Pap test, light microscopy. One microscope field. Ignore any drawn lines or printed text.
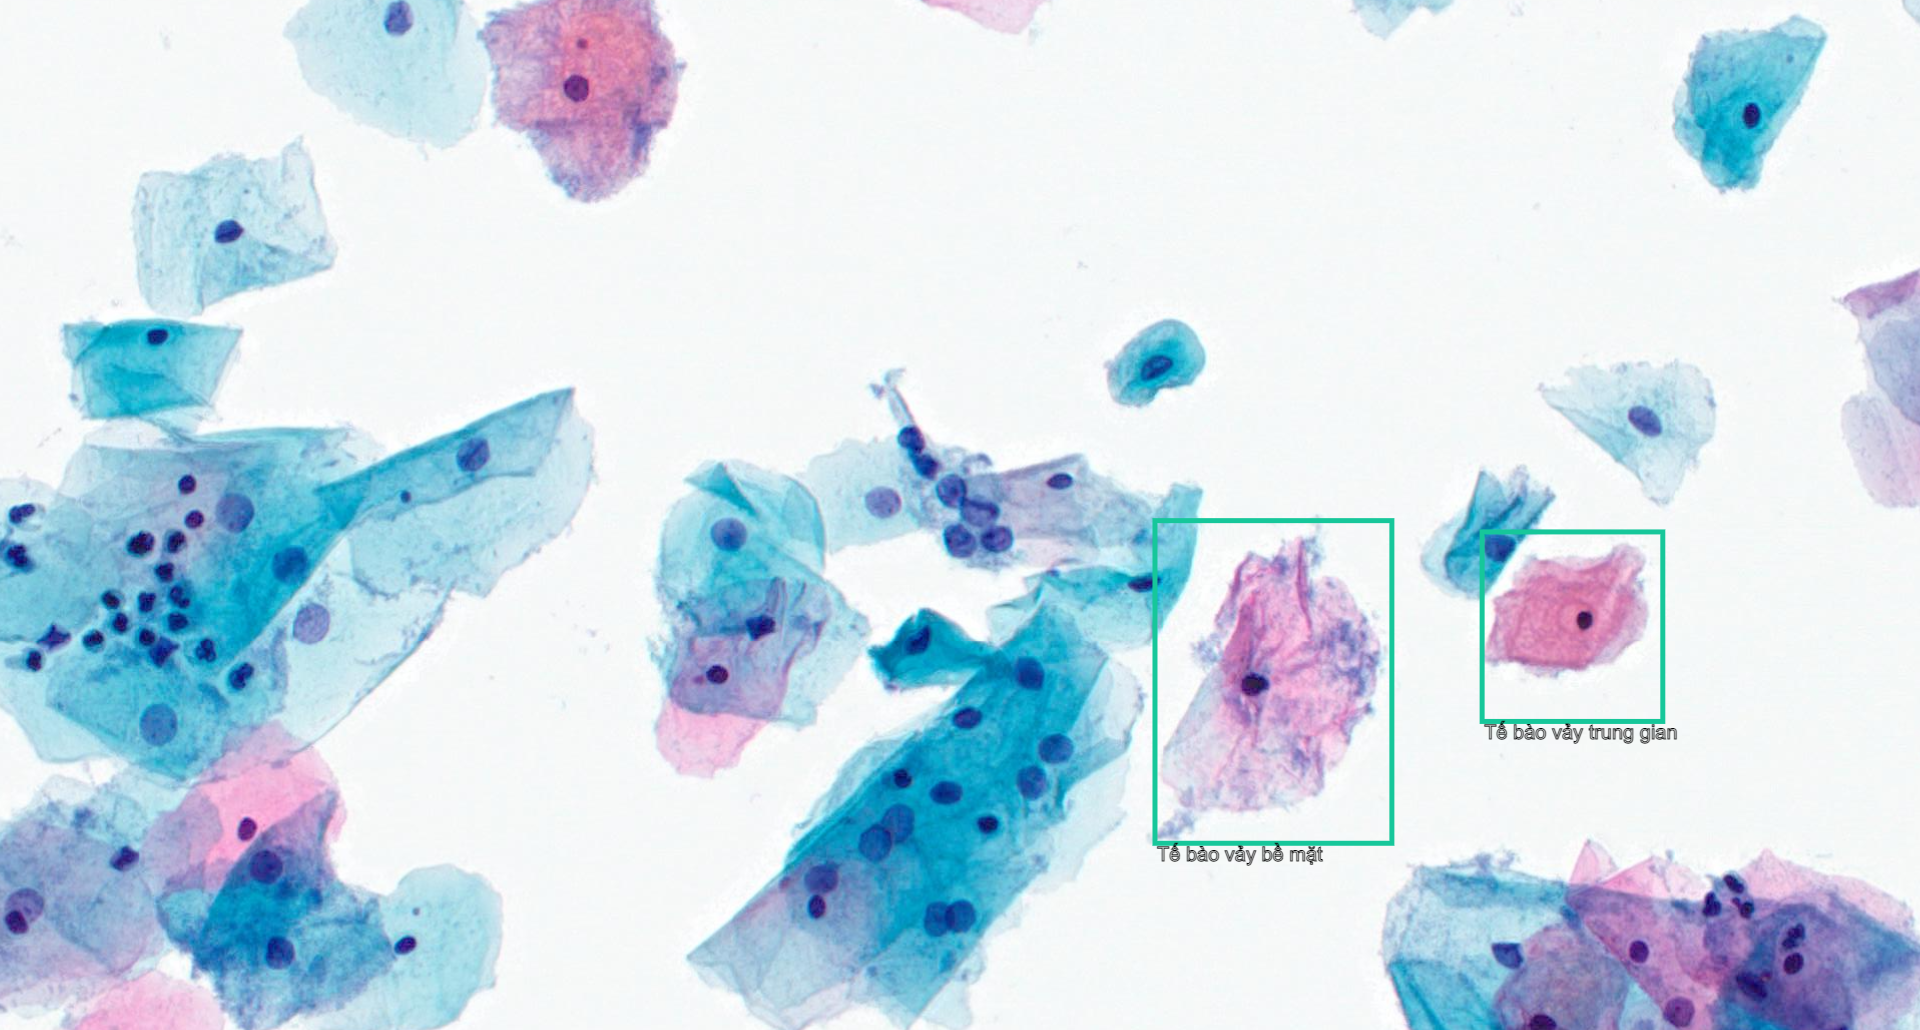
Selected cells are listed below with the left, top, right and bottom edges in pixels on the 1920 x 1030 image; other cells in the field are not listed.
Superficial squamous cell(s) at left=25, top=302, right=264, bottom=428
Intermediate squamous cell(s) at left=110, top=124, right=350, bottom=333
Intermediate squamous cell(s) at left=632, top=406, right=977, bottom=780
Intermediate squamous cell(s) at left=686, top=615, right=1159, bottom=1024
Intermediate squamous cell(s) at left=1090, top=304, right=1229, bottom=412
Superficial squamous cell(s) at left=1155, top=521, right=1392, bottom=843
Intermediate squamous cell(s) at left=1523, top=329, right=1757, bottom=521
Superficial squamous cell(s) at left=1658, top=4, right=1834, bottom=221